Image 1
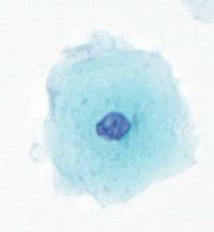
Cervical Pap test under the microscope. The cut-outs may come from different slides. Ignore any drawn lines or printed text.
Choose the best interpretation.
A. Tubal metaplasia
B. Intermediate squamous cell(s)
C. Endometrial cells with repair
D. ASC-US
B. Intermediate squamous cell(s)
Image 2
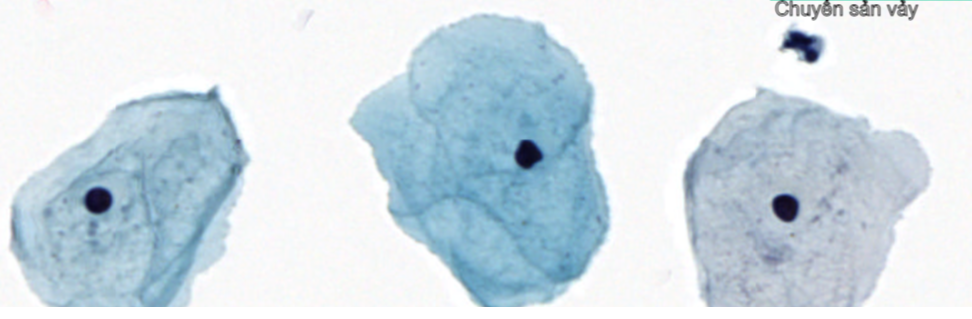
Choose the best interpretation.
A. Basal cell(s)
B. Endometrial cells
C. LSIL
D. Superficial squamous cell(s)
D. Superficial squamous cell(s)